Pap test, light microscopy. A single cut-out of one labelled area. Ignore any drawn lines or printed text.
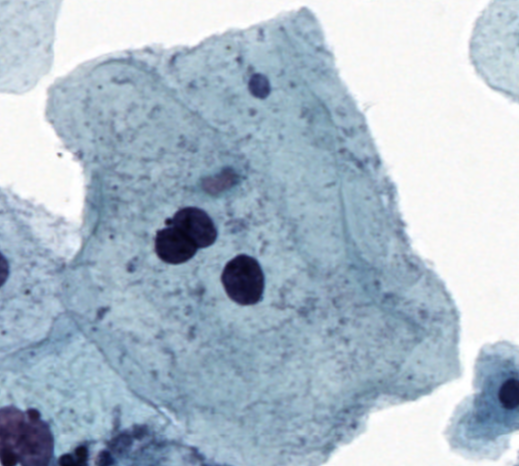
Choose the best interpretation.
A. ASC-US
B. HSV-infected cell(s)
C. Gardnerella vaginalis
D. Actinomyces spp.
C. Gardnerella vaginalis